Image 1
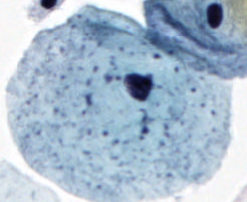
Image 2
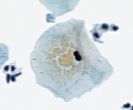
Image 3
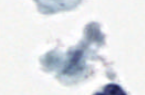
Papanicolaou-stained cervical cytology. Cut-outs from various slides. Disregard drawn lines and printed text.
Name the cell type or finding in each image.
Image 1: superficial squamous cell(s)
Image 2: intermediate squamous cell(s)
Image 3: Trichomonas vaginalis